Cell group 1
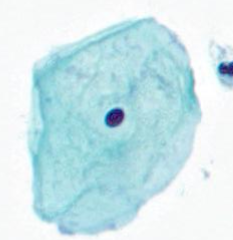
Pap test, light microscopy.
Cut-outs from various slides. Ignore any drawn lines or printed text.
{"finding": "superficial squamous cell(s)", "category": "normal cellular component"}
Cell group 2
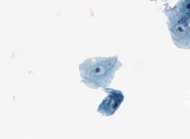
{"finding": "squamous cell(s) with a perinuclear halo"}
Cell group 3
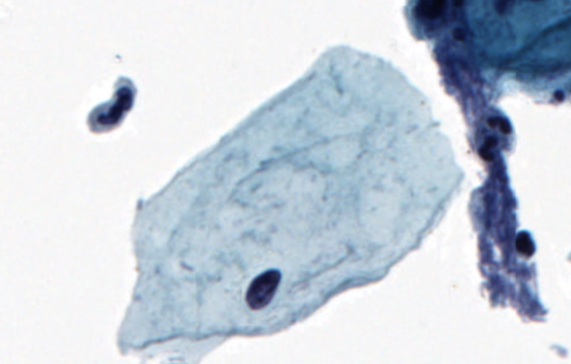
{"finding": "superficial squamous cell(s)", "category": "normal cellular component"}
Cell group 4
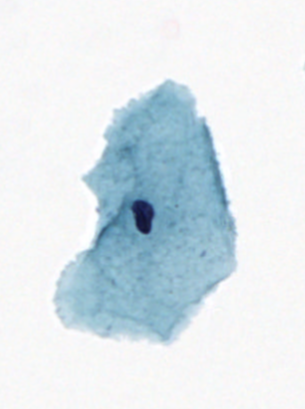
{"finding": "superficial squamous cell(s)", "category": "normal cellular component"}
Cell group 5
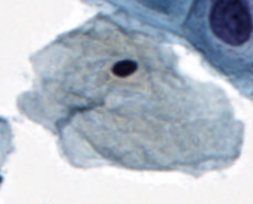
{"finding": "superficial squamous cell(s)", "category": "normal cellular component"}
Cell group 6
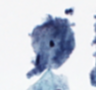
{"finding": "Gardnerella vaginalis", "category": "organism"}